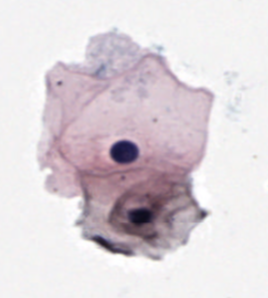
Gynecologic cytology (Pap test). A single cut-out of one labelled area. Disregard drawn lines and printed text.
Read as superficial squamous cell(s).